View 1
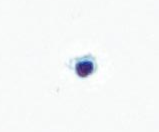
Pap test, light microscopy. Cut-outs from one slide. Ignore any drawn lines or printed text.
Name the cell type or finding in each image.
Lymphocyte(s).
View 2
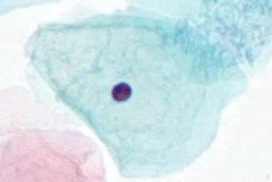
The finding here is superficial squamous cell(s).
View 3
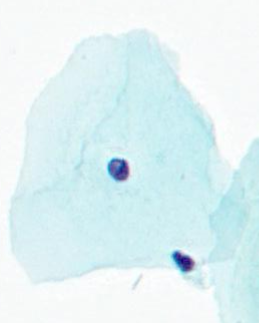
Read as superficial squamous cell(s).
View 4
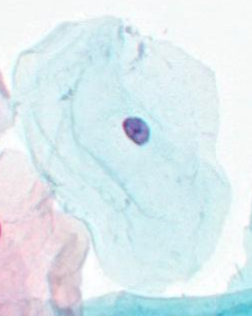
Interpretation: intermediate squamous cell(s).
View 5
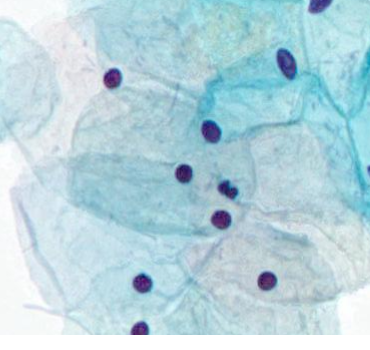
Superficial squamous cell(s).
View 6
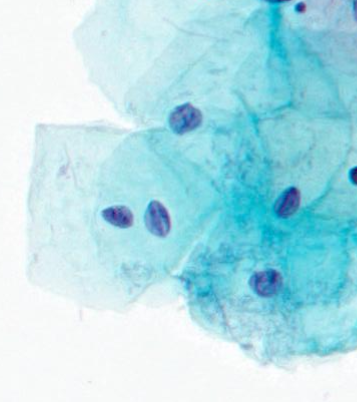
Read as intermediate squamous cell(s).
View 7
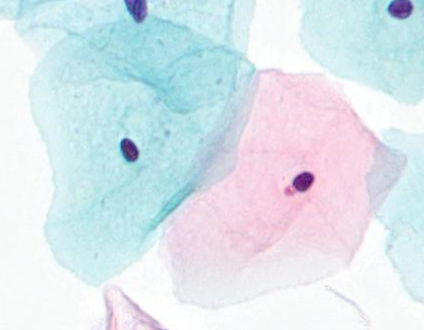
This shows superficial squamous cell(s).
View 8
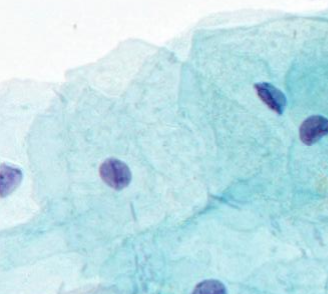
Intermediate squamous cell(s).